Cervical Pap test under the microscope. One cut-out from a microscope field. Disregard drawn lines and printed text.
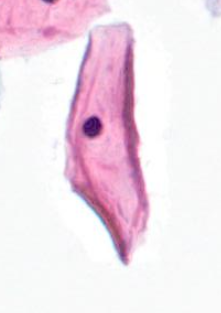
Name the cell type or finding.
Interpretation: superficial squamous cell(s).